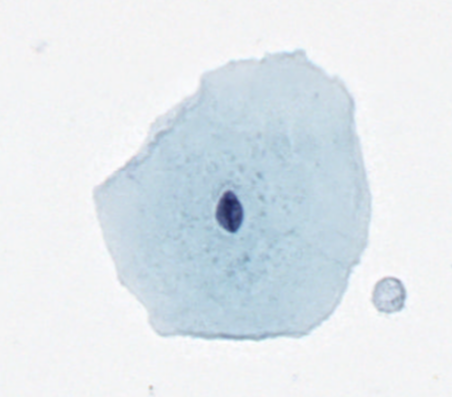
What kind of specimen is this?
Cervical cytology, Papanicolaou stain.
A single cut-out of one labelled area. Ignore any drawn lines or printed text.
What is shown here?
Read as intermediate squamous cell(s).